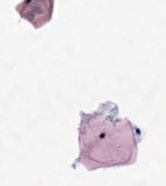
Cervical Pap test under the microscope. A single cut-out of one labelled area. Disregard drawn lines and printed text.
Finding: superficial squamous cell(s)
Category: normal cellular component